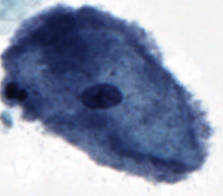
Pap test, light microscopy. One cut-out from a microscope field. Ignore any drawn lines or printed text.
Finding: Gardnerella vaginalis
Category: organism